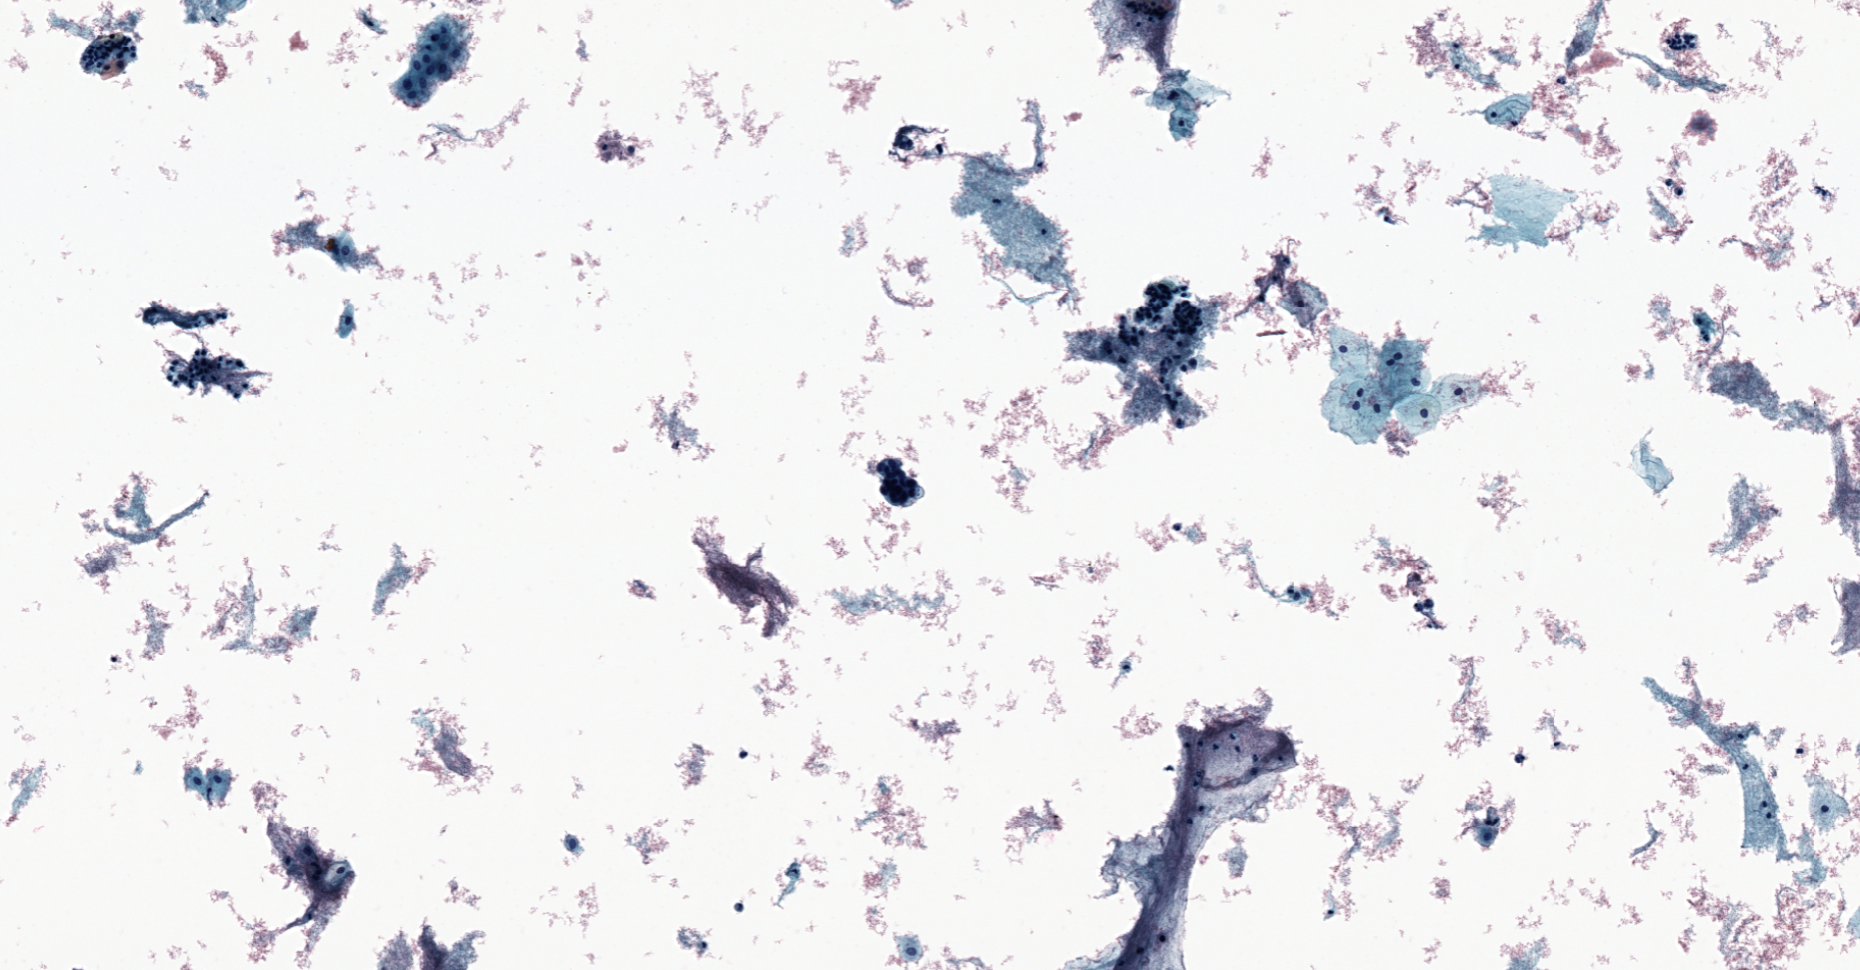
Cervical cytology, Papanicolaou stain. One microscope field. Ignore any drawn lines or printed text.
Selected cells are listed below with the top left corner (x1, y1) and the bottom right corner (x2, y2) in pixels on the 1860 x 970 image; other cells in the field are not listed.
1. Squamous metaplasia: x1=166, y1=738, x2=251, y2=814
2. Squamous metaplasia: x1=317, y1=296, x2=378, y2=349
3. Squamous metaplasia: x1=325, y1=219, x2=388, y2=282
4. Squamous metaplasia: x1=557, y1=823, x2=607, y2=867
5. Squamous metaplasia: x1=1460, y1=807, x2=1521, y2=869
6. Squamous metaplasia: x1=1684, y1=285, x2=1737, y2=353